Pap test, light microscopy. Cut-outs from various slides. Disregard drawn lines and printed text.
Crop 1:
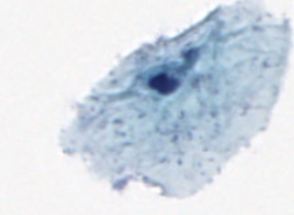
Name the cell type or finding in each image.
Seen here: superficial squamous cell(s) (category: normal cellular component).
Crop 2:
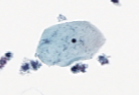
Superficial squamous cell(s).
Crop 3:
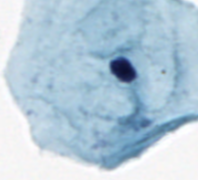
Read as superficial squamous cell(s).
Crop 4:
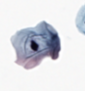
Atypical squamous cells of undetermined significance (ASC-US). Category: epithelial cell abnormality, squamous.
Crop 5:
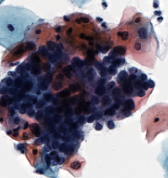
Seen here: atypical squamous cells of undetermined significance (ASC-US) (category: epithelial cell abnormality, squamous).
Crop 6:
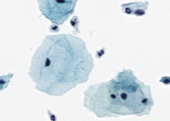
Intermediate squamous cell(s).